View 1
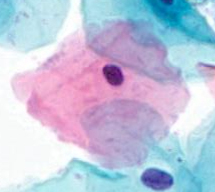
Cervical cytology, Papanicolaou stain.
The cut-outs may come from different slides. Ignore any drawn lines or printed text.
Finding: superficial squamous cell(s)
Category: normal cellular component
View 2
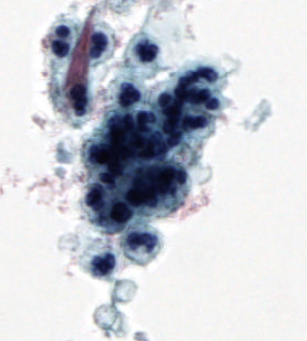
Finding: neutrophil(s)
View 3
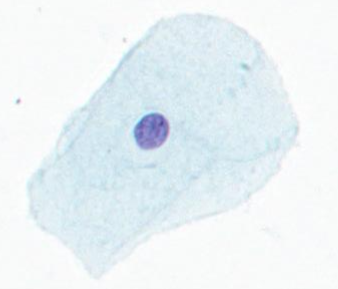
Finding: intermediate squamous cell(s)
Category: normal cellular component
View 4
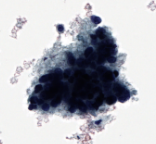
Finding: HSIL
Category: epithelial cell abnormality, squamous
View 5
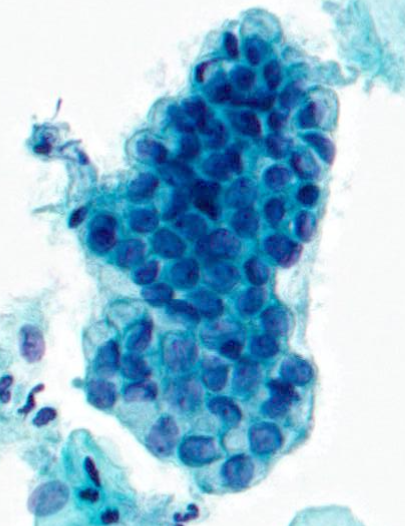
Finding: endocervical cell(s)
Category: normal cellular component
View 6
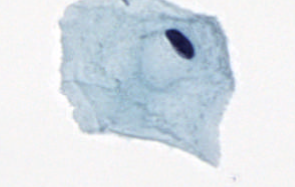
Finding: superficial squamous cell(s)
Category: normal cellular component
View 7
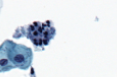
Finding: neutrophil(s)
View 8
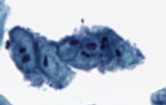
Finding: atypical squamous cells of undetermined significance (ASC-US)
Category: epithelial cell abnormality, squamous